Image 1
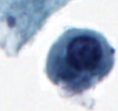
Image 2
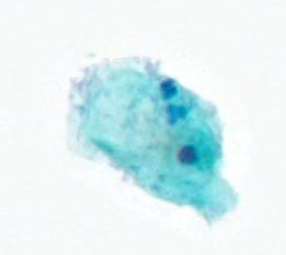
Cervical Pap test under the microscope.
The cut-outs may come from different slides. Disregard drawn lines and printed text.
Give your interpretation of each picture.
Image 1: squamous metaplasia
Image 2: superficial squamous cell(s)